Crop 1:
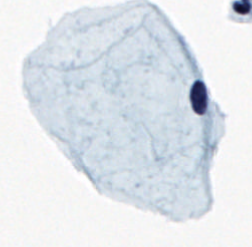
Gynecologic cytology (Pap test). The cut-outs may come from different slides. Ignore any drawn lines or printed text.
The finding here is intermediate squamous cell(s).
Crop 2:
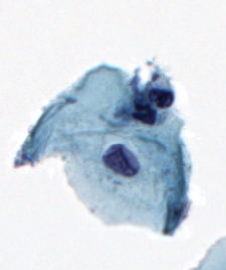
Intermediate squamous cell(s).
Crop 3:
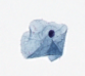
The finding here is intermediate squamous cell(s).
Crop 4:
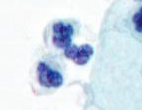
Read as polymorphonuclear neutrophil(s).
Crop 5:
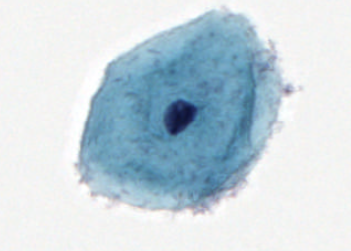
Intermediate squamous cell(s). Category: normal cellular component.
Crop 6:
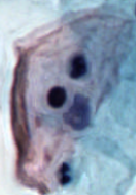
Keratotic change. Category: non-neoplastic finding.